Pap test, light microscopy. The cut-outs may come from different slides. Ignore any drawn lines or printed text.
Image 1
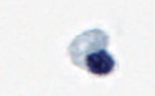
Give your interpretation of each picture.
This shows neutrophil(s).
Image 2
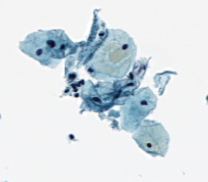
This shows intermediate squamous cell(s).
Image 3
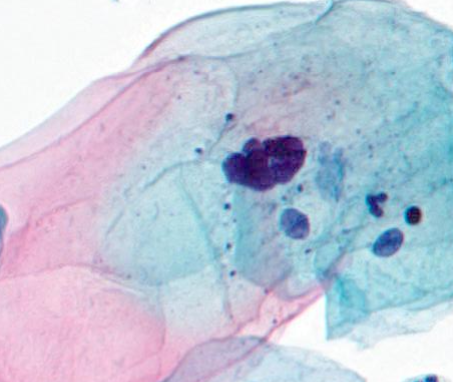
The finding here is intermediate squamous cell(s).
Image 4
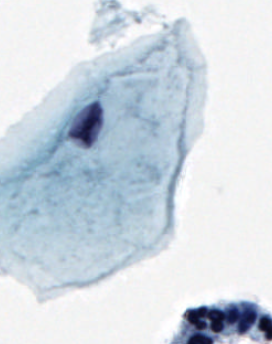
Intermediate squamous cell(s).
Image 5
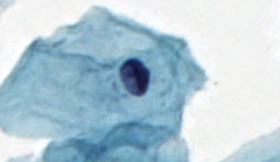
Read as intermediate squamous cell(s).